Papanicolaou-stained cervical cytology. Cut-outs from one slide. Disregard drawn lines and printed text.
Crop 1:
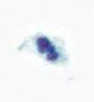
Finding: polymorphonuclear neutrophil(s)
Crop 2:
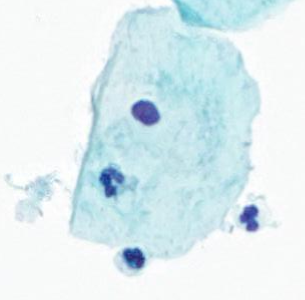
Finding: superficial squamous cell(s)
Category: normal cellular component
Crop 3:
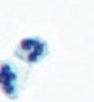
Finding: polymorphonuclear neutrophil(s)
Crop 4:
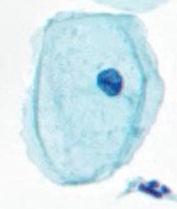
Finding: intermediate squamous cell(s)
Category: normal cellular component